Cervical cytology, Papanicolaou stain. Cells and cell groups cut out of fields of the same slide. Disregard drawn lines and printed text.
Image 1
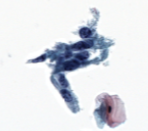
Interpretation: atypical glandular cells, favor neoplastic.
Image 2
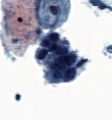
This shows atypical glandular cells, favor neoplastic.
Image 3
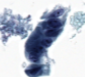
Seen here: atypical glandular cells, favor neoplastic (category: epithelial cell abnormality, glandular).